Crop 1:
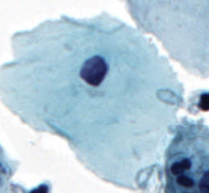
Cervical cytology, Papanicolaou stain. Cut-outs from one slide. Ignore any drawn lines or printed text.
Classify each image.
Seen here: superficial squamous cell(s) (category: normal cellular component).
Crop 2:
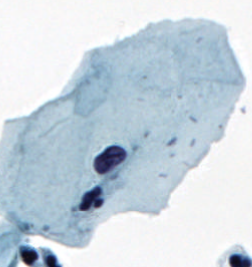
The finding here is superficial squamous cell(s).
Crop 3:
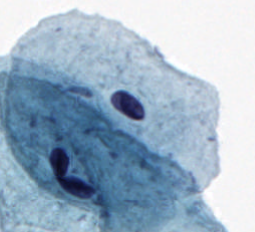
Superficial squamous cell(s). Category: normal cellular component.
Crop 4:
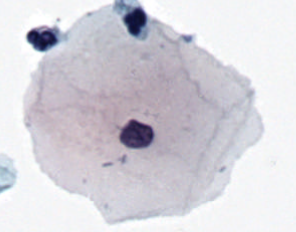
Read as intermediate squamous cell(s).